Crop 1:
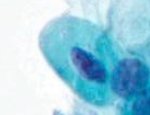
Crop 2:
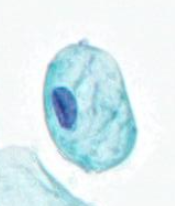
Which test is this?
Cervical cytology, Papanicolaou stain.
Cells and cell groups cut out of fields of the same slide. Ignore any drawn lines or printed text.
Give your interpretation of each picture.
Crop 1: atypical squamous cells of undetermined significance (ASC-US)
Crop 2: squamous cell(s) with repair